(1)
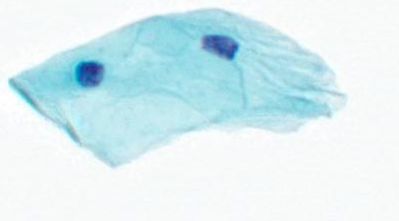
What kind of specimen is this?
Papanicolaou-stained cervical cytology.
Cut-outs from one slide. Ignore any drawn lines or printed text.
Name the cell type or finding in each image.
Intermediate squamous cell(s).
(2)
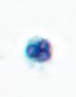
The finding here is neutrophil(s).
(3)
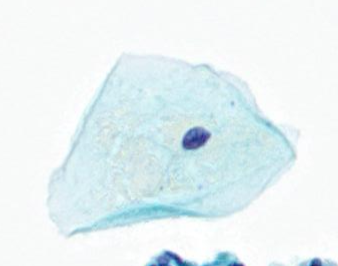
Read as intermediate squamous cell(s).
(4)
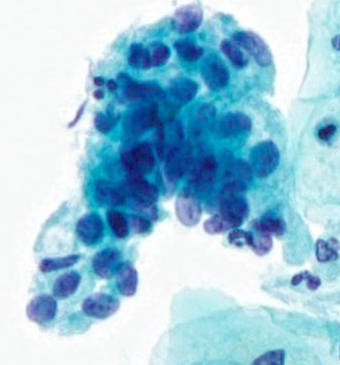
Endocervical glandular cell(s). Category: normal cellular component.
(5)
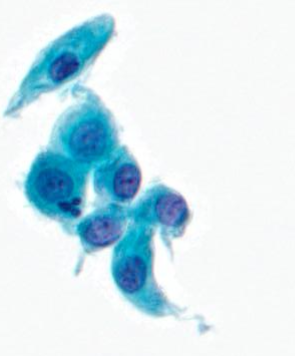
Squamous metaplasia.
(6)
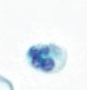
Interpretation: neutrophil(s).
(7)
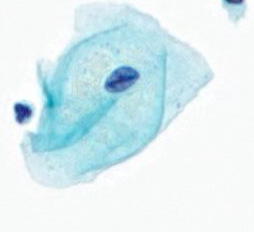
Intermediate squamous cell(s). Category: normal cellular component.
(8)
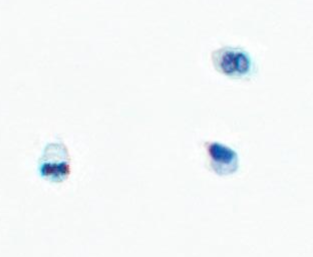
Interpretation: neutrophil(s).